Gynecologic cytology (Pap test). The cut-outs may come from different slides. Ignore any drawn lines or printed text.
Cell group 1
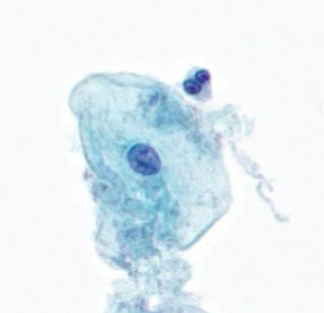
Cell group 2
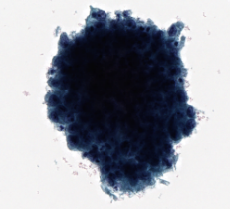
Cell group 1: intermediate squamous cell(s)
Cell group 2: high-grade squamous intraepithelial lesion (HSIL)